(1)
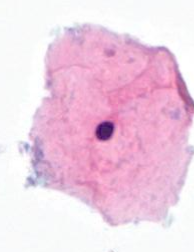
Papanicolaou-stained cervical cytology.
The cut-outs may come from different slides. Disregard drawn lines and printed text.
Read as superficial squamous cell(s).
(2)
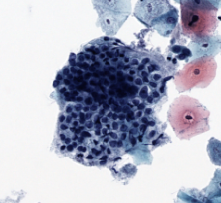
Endocervical glandular cell(s). Category: normal cellular component.
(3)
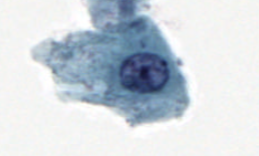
Squamous cell(s) with repair.
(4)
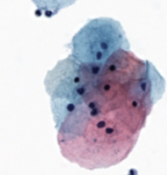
The finding here is superficial squamous cell(s).
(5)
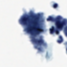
Bacteria morphologically consistent with Actinomyces spp.
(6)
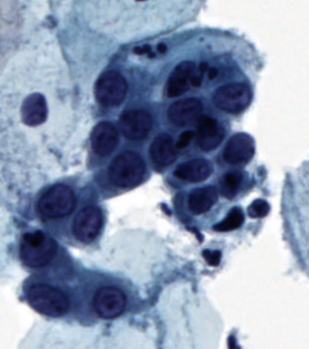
The finding here is squamous metaplasia.